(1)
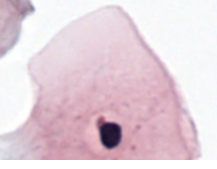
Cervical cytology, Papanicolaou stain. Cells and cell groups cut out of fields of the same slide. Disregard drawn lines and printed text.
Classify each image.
This shows superficial squamous cell(s).
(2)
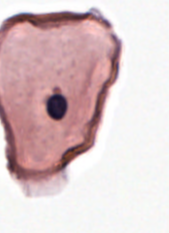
This shows superficial squamous cell(s).
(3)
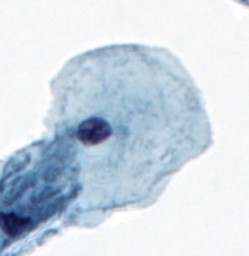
Intermediate squamous cell(s).